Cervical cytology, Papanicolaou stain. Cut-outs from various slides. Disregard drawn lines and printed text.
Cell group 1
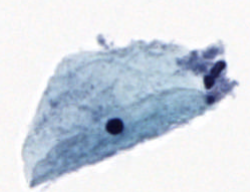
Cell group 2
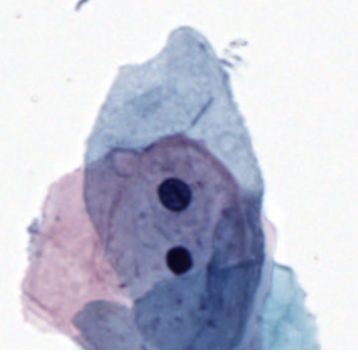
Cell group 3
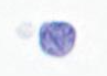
{"cell_group_1": "superficial squamous cell(s)", "cell_group_2": "intermediate squamous cell(s)", "cell_group_3": "lymphocyte(s)"}